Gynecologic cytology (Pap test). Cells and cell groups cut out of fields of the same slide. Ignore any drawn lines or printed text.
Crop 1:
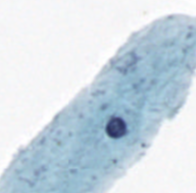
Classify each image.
Read as superficial squamous cell(s).
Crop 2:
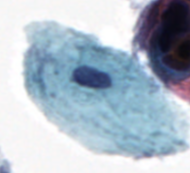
The finding here is intermediate squamous cell(s).
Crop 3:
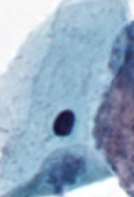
This shows superficial squamous cell(s).